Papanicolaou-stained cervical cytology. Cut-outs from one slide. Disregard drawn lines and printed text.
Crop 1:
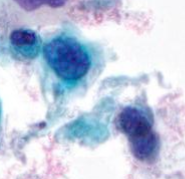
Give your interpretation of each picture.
The finding here is high-grade squamous intraepithelial lesion (HSIL).
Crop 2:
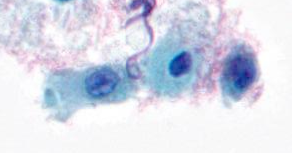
Read as high-grade squamous intraepithelial lesion (HSIL).
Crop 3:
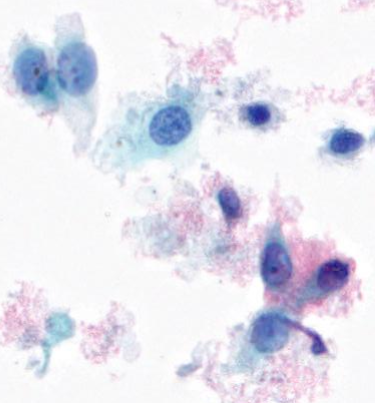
This shows high-grade squamous intraepithelial lesion (HSIL).
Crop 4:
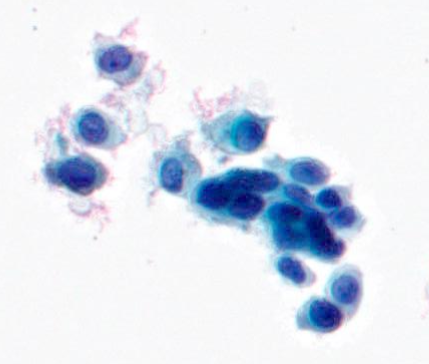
Seen here: high-grade squamous intraepithelial lesion (HSIL) (category: epithelial cell abnormality, squamous).